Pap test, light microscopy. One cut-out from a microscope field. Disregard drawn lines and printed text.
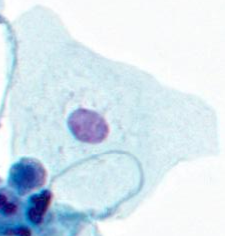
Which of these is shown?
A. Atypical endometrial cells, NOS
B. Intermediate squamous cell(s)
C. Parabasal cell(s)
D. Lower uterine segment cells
B. Intermediate squamous cell(s)